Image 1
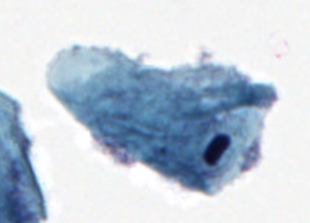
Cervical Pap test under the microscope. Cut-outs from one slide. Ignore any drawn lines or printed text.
The finding here is superficial squamous cell(s).
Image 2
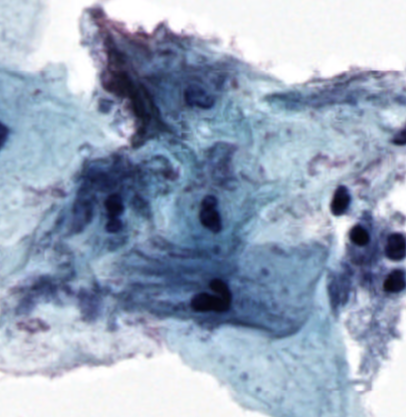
This shows shift in flora suggestive of bacterial vaginosis.
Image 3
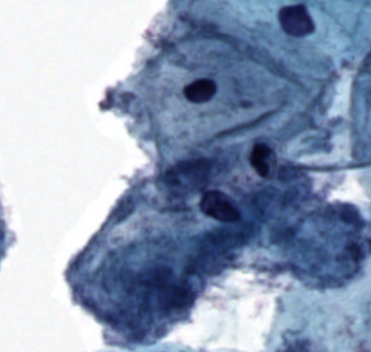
This shows shift in flora suggestive of bacterial vaginosis.
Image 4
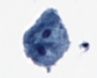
Read as shift in flora suggestive of bacterial vaginosis.